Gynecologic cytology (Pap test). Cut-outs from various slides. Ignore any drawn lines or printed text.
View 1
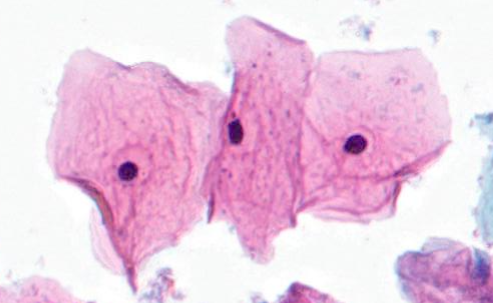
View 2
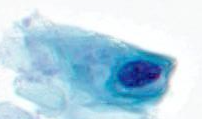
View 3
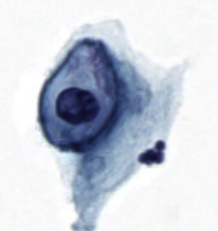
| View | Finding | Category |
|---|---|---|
| 1 | superficial squamous cell(s) | normal cellular component |
| 2 | atypical squamous cells of undetermined significance (ASC-US) | epithelial cell abnormality, squamous |
| 3 | low-grade squamous intraepithelial lesion (LSIL) | epithelial cell abnormality, squamous |